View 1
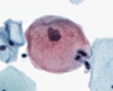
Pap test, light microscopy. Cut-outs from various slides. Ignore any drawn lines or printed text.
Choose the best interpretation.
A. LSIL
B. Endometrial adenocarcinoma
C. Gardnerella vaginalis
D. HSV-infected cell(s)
A. LSIL
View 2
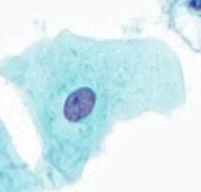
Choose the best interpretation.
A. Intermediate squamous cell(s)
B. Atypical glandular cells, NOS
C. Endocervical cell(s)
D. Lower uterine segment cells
A. Intermediate squamous cell(s)